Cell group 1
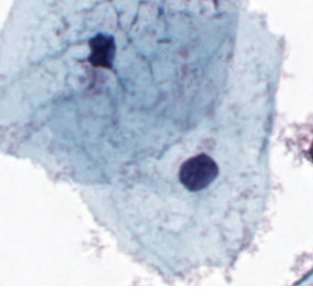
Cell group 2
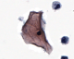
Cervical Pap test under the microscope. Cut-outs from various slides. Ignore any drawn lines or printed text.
{"cell_group_1": "intermediate squamous cell(s)", "cell_group_2": "superficial squamous cell(s)"}